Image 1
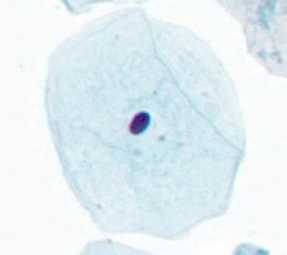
Cervical cytology, Papanicolaou stain.
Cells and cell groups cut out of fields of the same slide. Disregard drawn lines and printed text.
Superficial squamous cell(s).
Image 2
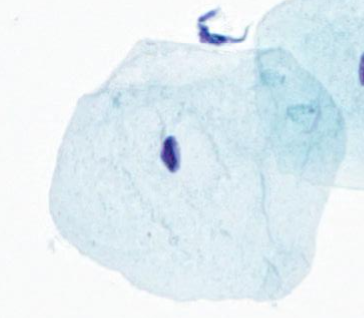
Superficial squamous cell(s).
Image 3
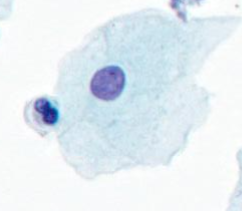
The finding here is intermediate squamous cell(s).
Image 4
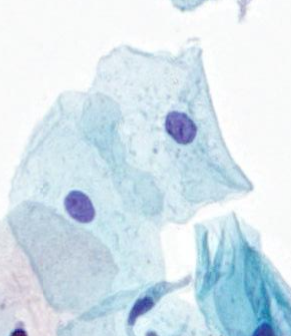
Seen here: intermediate squamous cell(s) (category: normal cellular component).
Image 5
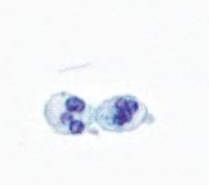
The finding here is polymorphonuclear neutrophil(s).
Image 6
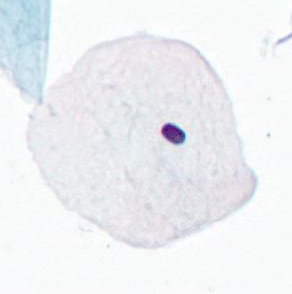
Seen here: superficial squamous cell(s) (category: normal cellular component).
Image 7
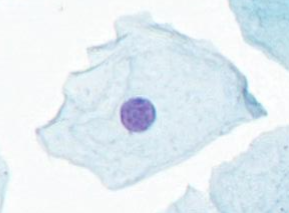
Read as intermediate squamous cell(s).
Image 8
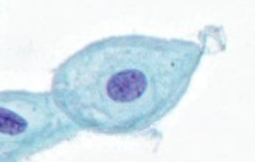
This shows parabasal cell(s).